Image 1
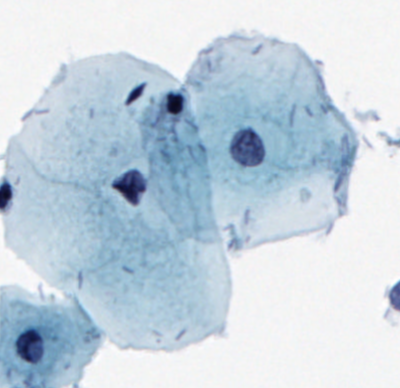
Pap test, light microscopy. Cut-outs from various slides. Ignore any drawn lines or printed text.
The finding here is intermediate squamous cell(s).
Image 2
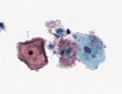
Seen here: Trichomonas vaginalis (category: organism).
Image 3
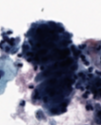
Endocervical cell(s). Category: normal cellular component.